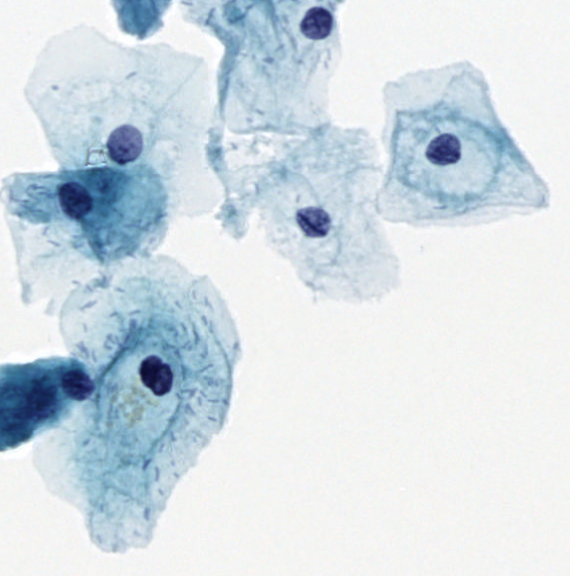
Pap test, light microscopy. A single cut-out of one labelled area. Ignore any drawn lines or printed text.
Seen here: intermediate squamous cell(s) (category: normal cellular component).